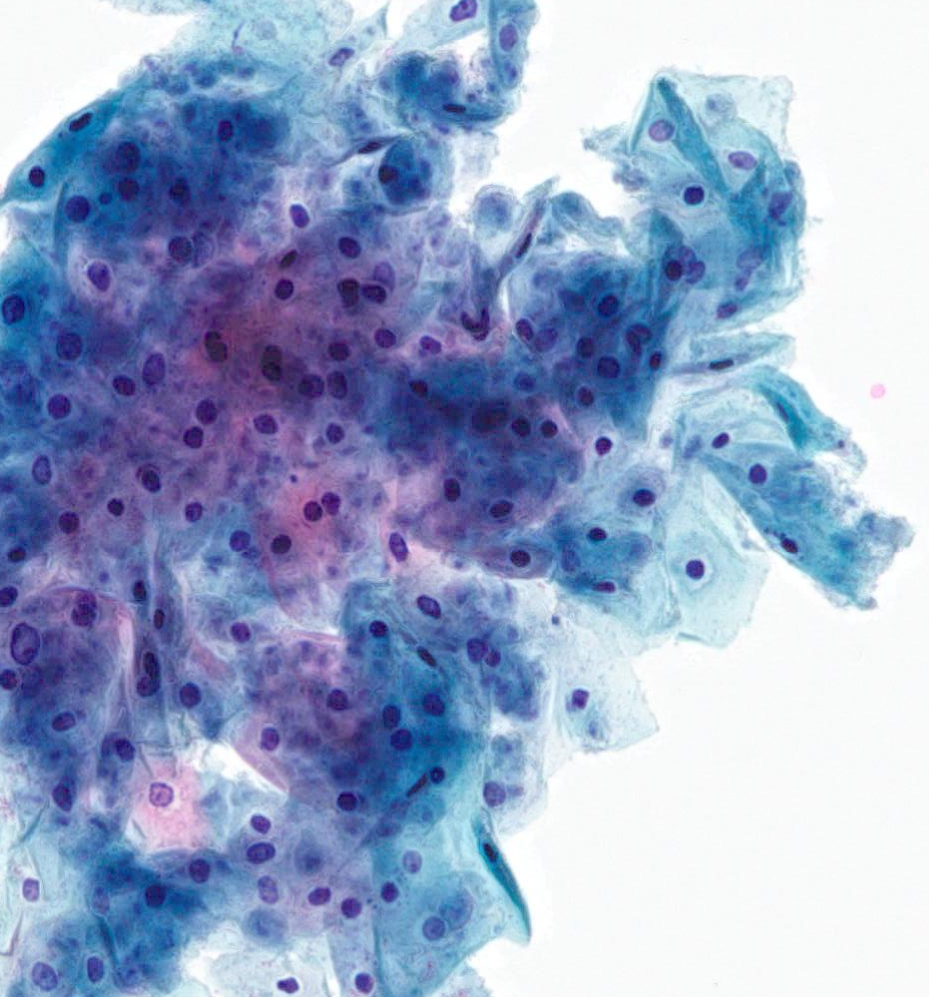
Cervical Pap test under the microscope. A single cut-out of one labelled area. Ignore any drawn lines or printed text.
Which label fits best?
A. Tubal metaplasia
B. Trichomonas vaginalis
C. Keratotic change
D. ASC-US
B. Trichomonas vaginalis